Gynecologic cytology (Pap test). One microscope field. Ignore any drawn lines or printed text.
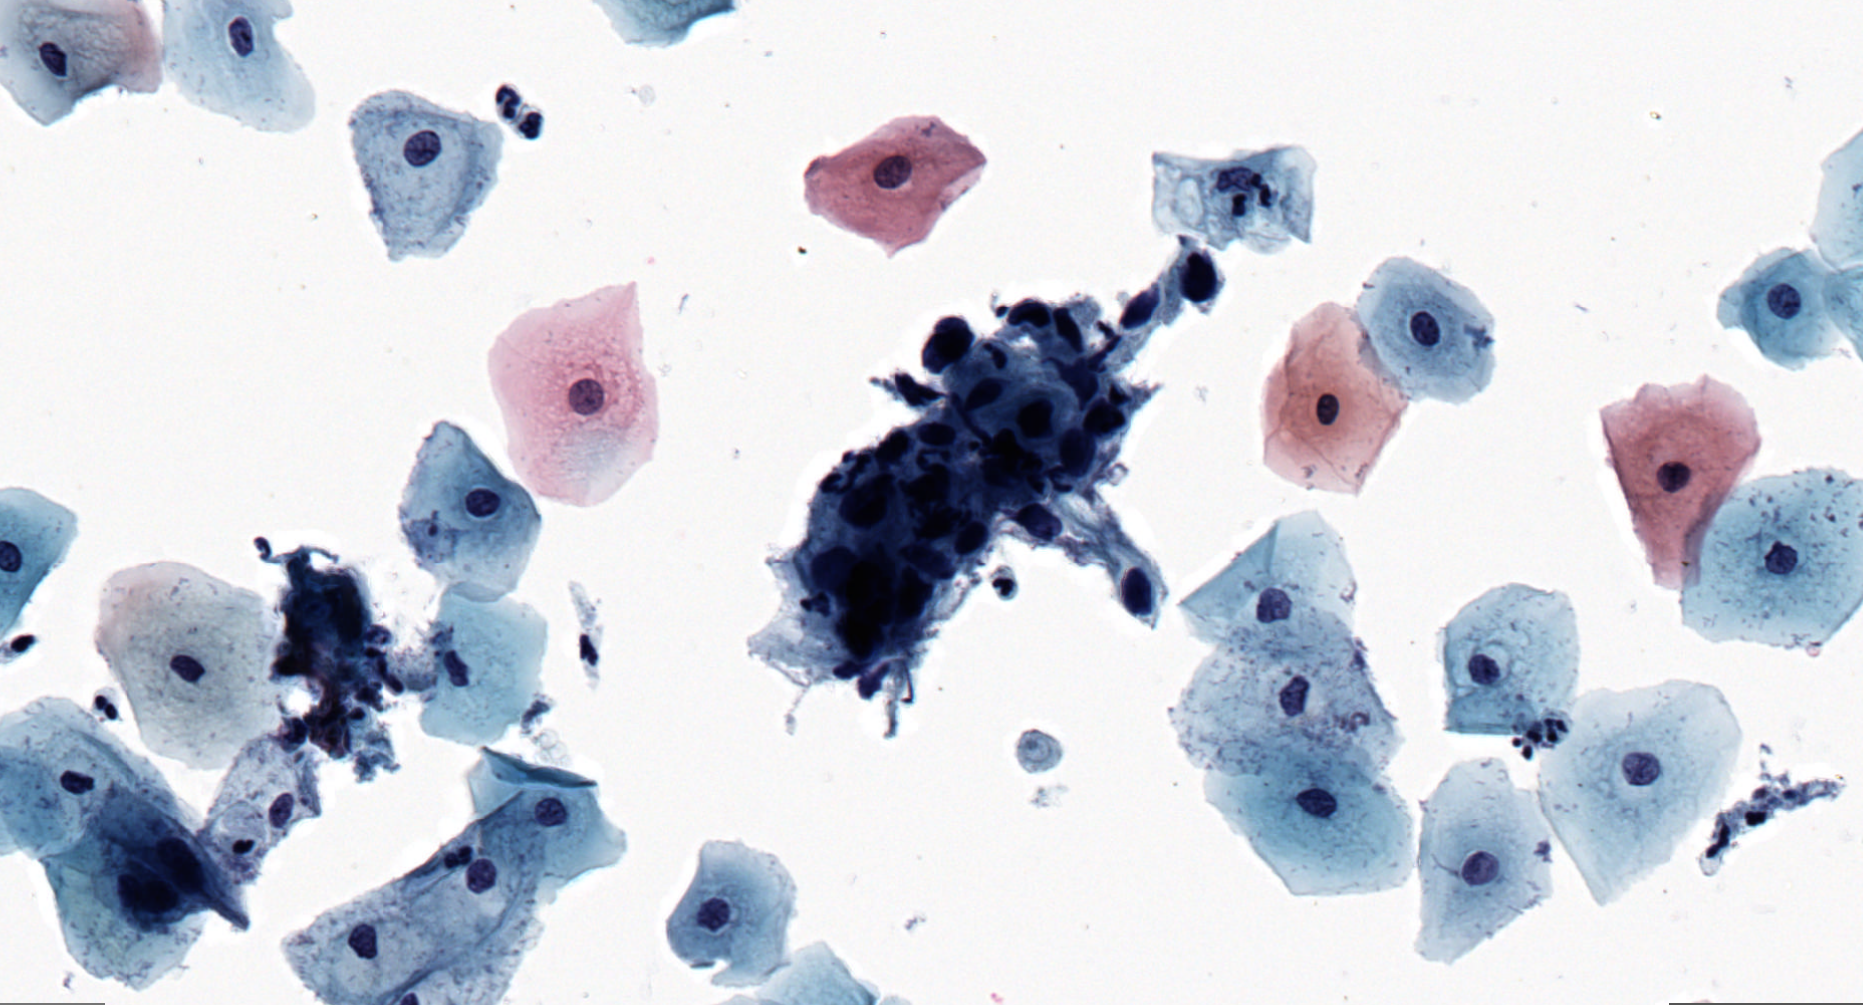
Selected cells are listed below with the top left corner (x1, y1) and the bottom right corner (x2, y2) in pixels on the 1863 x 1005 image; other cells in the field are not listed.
1. Superficial squamous cell(s): x1=64, y1=513, x2=318, y2=783
2. ASC-H: x1=705, y1=226, x2=1247, y2=756
3. Superficial squamous cell(s): x1=1239, y1=251, x2=1408, y2=504